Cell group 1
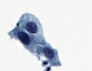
Cervical cytology, Papanicolaou stain.
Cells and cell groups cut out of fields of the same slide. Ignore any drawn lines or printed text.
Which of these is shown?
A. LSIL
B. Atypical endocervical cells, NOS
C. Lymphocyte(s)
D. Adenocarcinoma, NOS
A. LSIL
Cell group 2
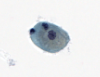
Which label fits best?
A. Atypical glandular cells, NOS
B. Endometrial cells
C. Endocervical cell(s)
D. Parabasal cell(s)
D. Parabasal cell(s)